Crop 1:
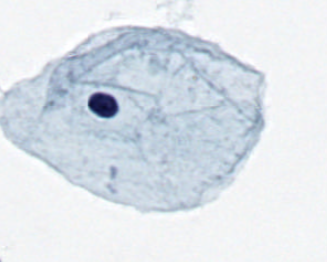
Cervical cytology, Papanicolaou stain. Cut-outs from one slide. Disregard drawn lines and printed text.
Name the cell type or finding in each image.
Seen here: superficial squamous cell(s) (category: normal cellular component).
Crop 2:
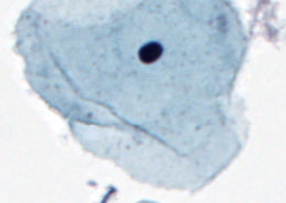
Interpretation: superficial squamous cell(s).
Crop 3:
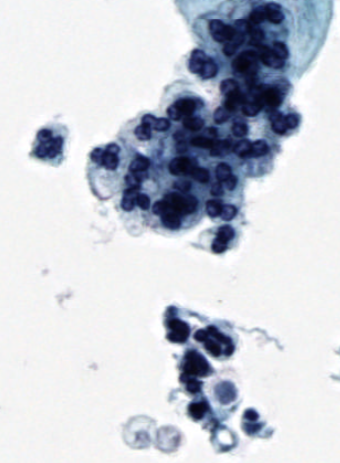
Interpretation: neutrophil(s).
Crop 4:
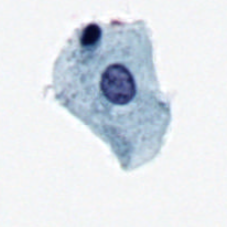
Interpretation: intermediate squamous cell(s).
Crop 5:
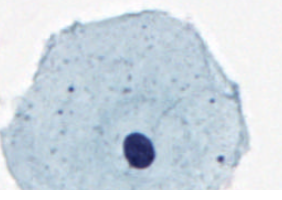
Intermediate squamous cell(s).
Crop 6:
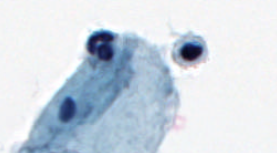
Interpretation: superficial squamous cell(s).